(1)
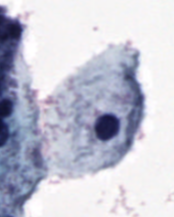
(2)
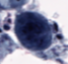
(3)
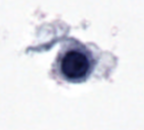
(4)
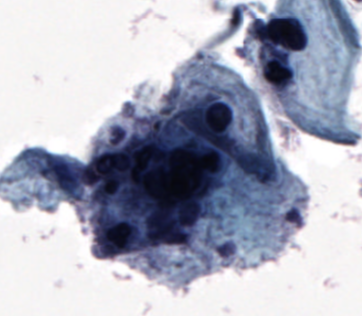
Cervical Pap test under the microscope.
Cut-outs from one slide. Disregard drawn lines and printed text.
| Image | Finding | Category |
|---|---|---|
| 1 | superficial squamous cell(s) | normal cellular component |
| 2 | cell(s) infected with herpes simplex virus (HSV) | organism |
| 3 | histiocyte(s) | - |
| 4 | Gardnerella vaginalis | organism |